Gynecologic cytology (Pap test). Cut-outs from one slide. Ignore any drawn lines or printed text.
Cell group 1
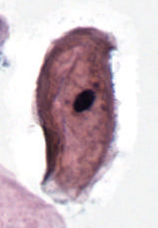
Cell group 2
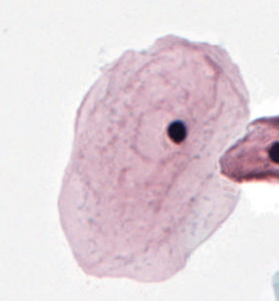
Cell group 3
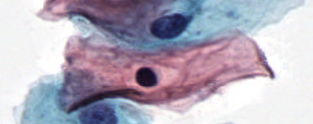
{"cell_group_1": "superficial squamous cell(s)", "cell_group_2": "superficial squamous cell(s)", "cell_group_3": "superficial squamous cell(s)"}